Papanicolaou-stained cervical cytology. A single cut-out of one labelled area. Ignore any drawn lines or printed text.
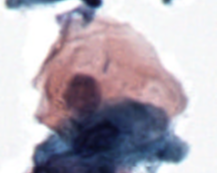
{"finding": "keratotic change", "category": "non-neoplastic finding"}